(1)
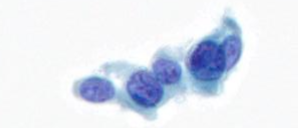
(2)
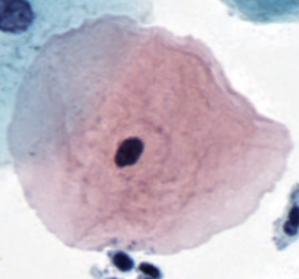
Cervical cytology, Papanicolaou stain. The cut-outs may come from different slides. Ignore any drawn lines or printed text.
Image 1: endocervical cell(s)
Image 2: superficial squamous cell(s)